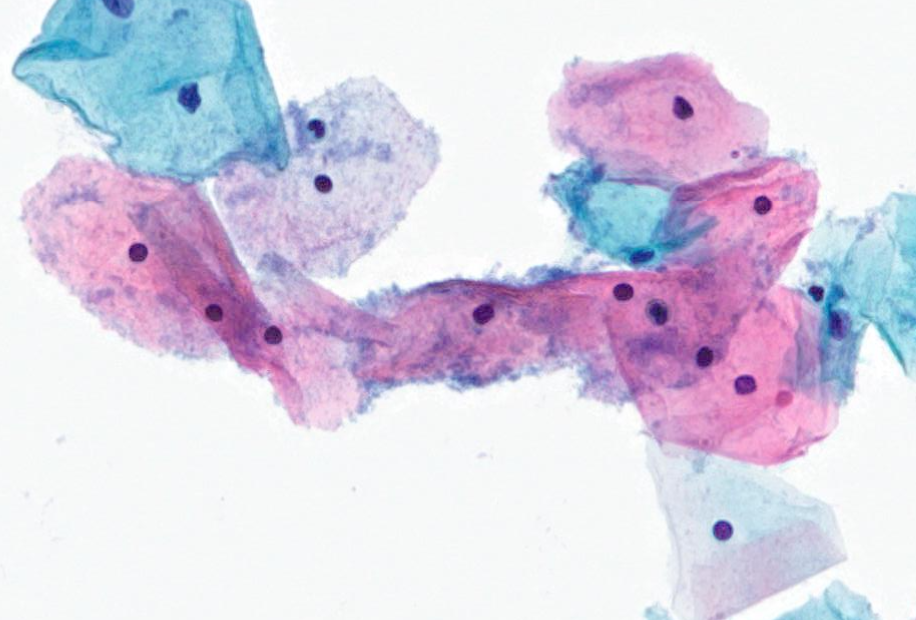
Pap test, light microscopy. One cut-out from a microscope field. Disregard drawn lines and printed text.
Finding: superficial squamous cell(s)
Category: normal cellular component